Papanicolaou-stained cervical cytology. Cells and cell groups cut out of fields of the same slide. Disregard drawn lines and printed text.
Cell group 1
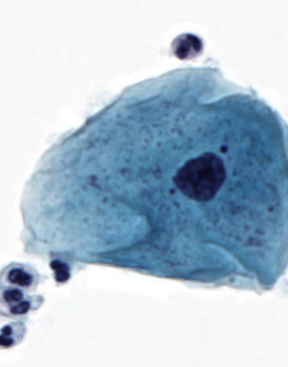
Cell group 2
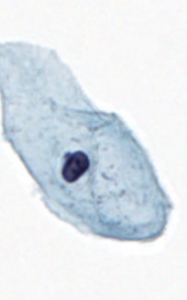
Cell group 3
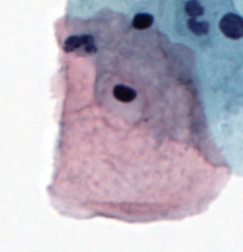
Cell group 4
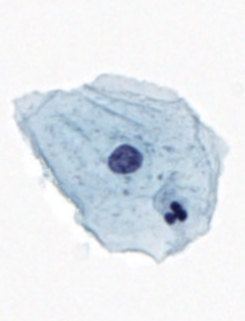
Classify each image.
Cell group 1: atypical squamous cells of undetermined significance (ASC-US)
Cell group 2: intermediate squamous cell(s)
Cell group 3: superficial squamous cell(s)
Cell group 4: intermediate squamous cell(s)